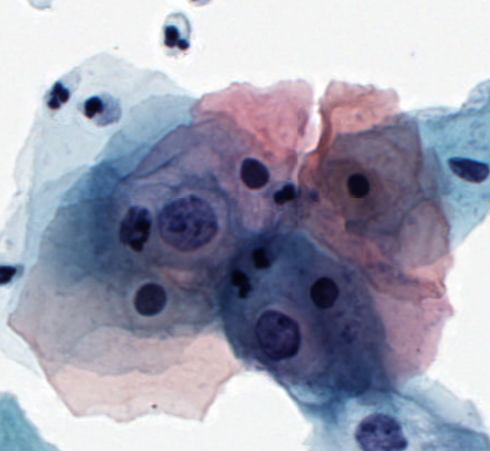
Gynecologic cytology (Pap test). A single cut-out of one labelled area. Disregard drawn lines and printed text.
Seen here: LSIL (category: epithelial cell abnormality, squamous).